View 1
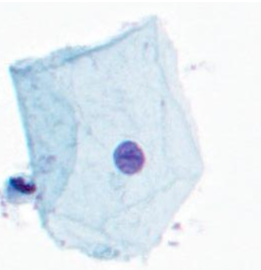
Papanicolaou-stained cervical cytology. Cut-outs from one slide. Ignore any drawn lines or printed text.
{"finding": "intermediate squamous cell(s)", "category": "normal cellular component"}
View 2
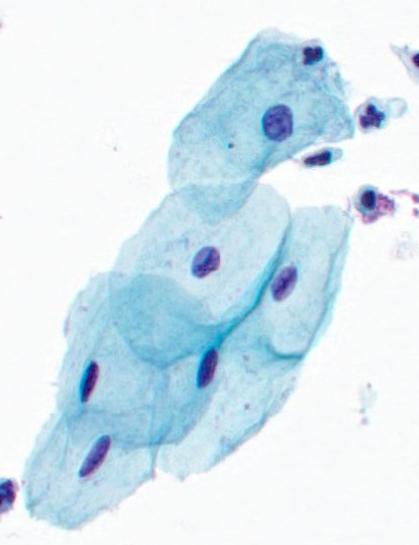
{"finding": "intermediate squamous cell(s)", "category": "normal cellular component"}
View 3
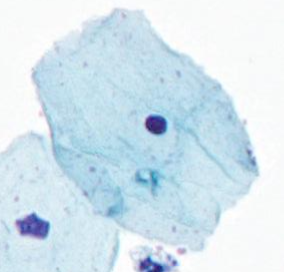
{"finding": "superficial squamous cell(s)", "category": "normal cellular component"}
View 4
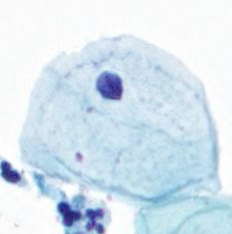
{"finding": "intermediate squamous cell(s)", "category": "normal cellular component"}